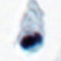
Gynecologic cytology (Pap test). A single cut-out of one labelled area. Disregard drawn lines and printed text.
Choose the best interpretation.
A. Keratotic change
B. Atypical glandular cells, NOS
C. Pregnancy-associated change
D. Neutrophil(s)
D. Neutrophil(s)